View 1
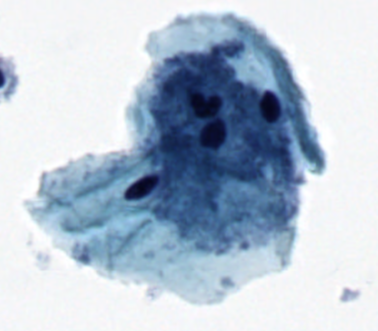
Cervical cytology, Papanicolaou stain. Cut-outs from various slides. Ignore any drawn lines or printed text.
Seen here: Gardnerella vaginalis (category: organism).
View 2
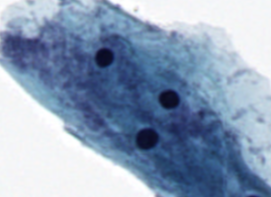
Interpretation: Gardnerella vaginalis.
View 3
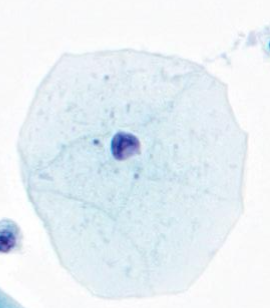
Read as superficial squamous cell(s).
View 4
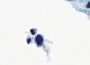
Interpretation: neutrophil(s).
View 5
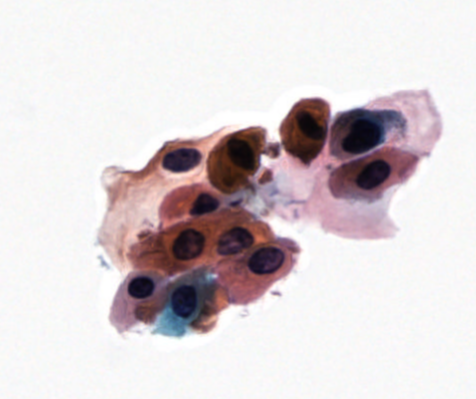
LSIL. Category: epithelial cell abnormality, squamous.